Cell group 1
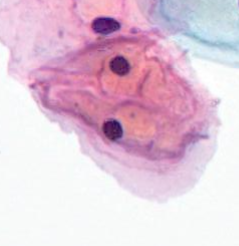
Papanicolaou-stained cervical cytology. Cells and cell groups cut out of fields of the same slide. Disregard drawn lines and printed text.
Read as superficial squamous cell(s).
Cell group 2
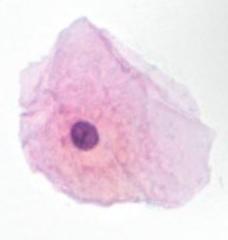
Superficial squamous cell(s). Category: normal cellular component.
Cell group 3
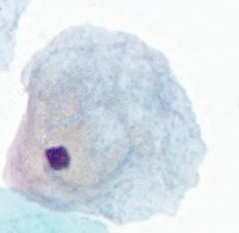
Superficial squamous cell(s). Category: normal cellular component.
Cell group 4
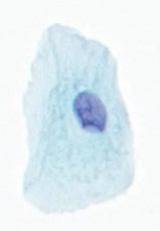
Read as intermediate squamous cell(s).
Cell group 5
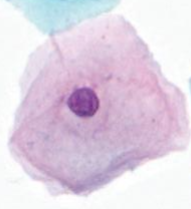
Read as superficial squamous cell(s).
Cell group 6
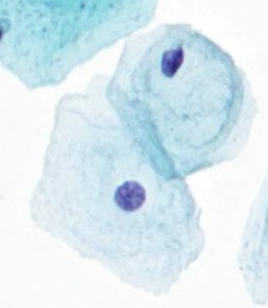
Seen here: intermediate squamous cell(s) (category: normal cellular component).